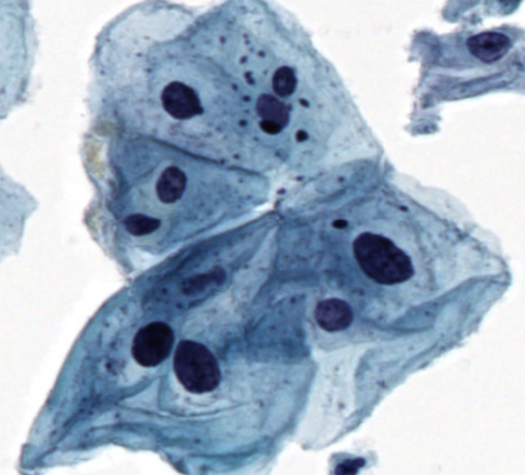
Pap test, light microscopy.
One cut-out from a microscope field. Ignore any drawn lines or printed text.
This shows atypical squamous cells of undetermined significance (ASC-US).